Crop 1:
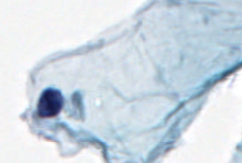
Pap test, light microscopy.
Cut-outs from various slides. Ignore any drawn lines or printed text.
Finding: superficial squamous cell(s)
Category: normal cellular component
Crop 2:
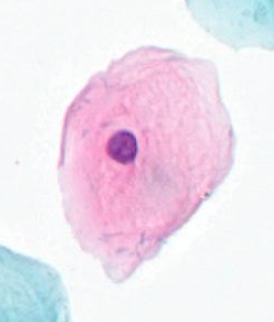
Finding: superficial squamous cell(s)
Category: normal cellular component
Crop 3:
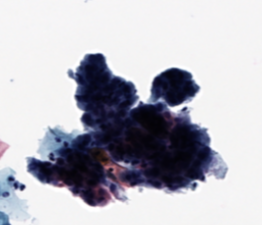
Finding: endometrial cells